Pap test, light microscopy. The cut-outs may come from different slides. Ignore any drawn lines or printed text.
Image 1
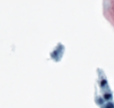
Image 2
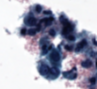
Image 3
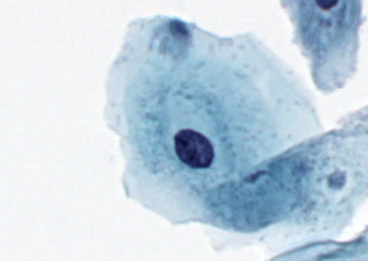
Image 1: Trichomonas vaginalis
Image 2: cell(s) infected with herpes simplex virus (HSV)
Image 3: intermediate squamous cell(s)